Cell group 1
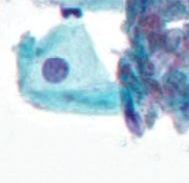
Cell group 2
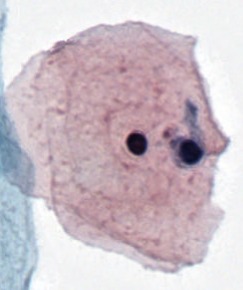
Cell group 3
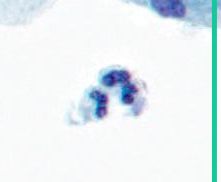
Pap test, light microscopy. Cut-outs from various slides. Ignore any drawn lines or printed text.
Cell group 1: intermediate squamous cell(s)
Cell group 2: superficial squamous cell(s)
Cell group 3: neutrophil(s)